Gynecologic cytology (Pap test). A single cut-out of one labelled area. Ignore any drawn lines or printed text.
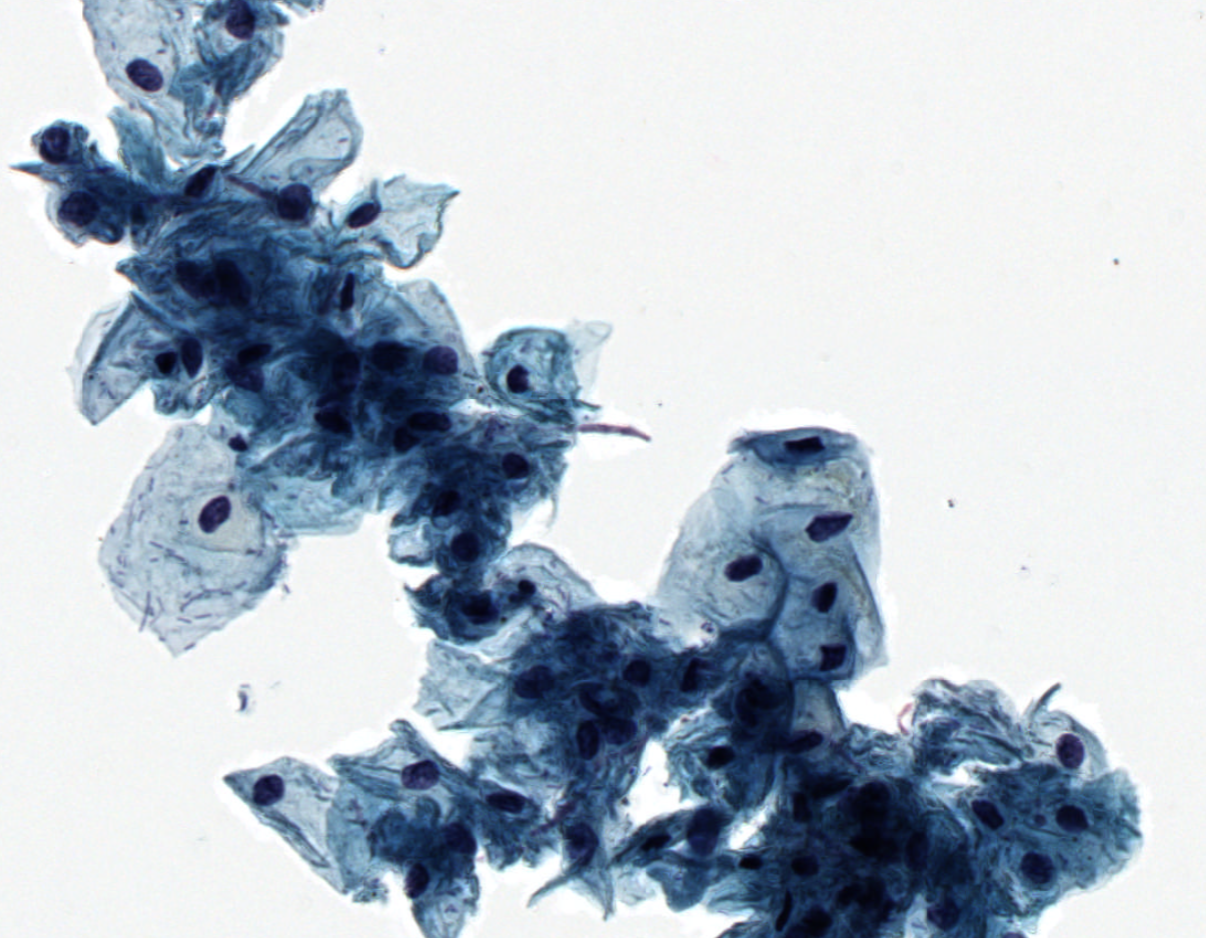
Intermediate squamous cell(s). Category: normal cellular component.